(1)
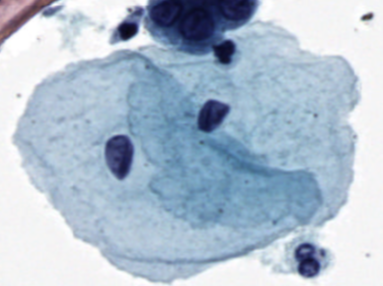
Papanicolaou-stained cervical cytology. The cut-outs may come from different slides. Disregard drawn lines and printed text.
Seen here: intermediate squamous cell(s) (category: normal cellular component).
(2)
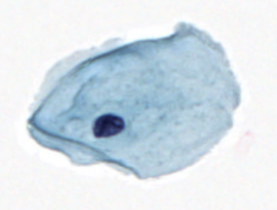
Read as intermediate squamous cell(s).